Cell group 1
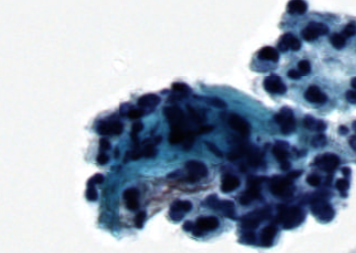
Cervical Pap test under the microscope.
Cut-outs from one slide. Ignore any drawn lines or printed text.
The finding here is neutrophil(s).
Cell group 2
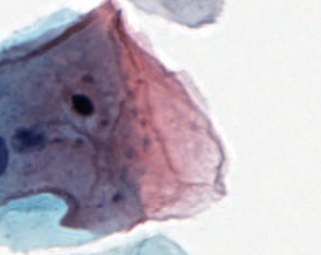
Seen here: superficial squamous cell(s) (category: normal cellular component).
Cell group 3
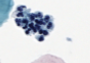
Neutrophil(s).
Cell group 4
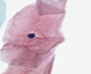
Superficial squamous cell(s).
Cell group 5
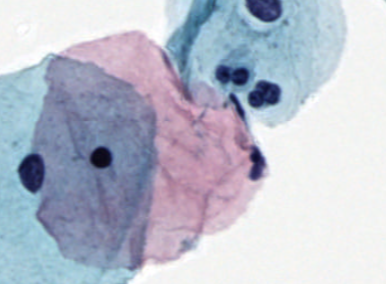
Interpretation: superficial squamous cell(s).